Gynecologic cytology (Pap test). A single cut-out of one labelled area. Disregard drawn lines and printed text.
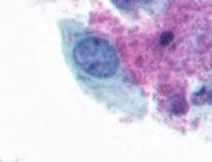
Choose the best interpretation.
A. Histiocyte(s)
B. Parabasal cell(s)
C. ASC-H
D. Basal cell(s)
C. ASC-H